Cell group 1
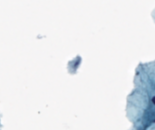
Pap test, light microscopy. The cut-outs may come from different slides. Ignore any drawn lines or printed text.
Finding: Trichomonas vaginalis
Category: organism
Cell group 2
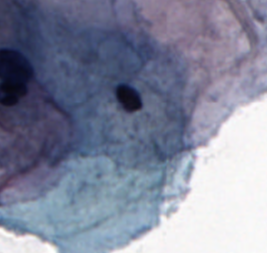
Finding: superficial squamous cell(s)
Category: normal cellular component
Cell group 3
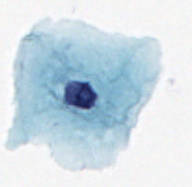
Finding: intermediate squamous cell(s)
Category: normal cellular component